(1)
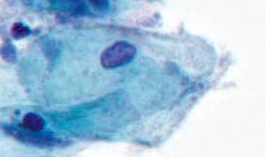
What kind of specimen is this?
Gynecologic cytology (Pap test).
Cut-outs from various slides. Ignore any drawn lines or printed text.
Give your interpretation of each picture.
This shows intermediate squamous cell(s).
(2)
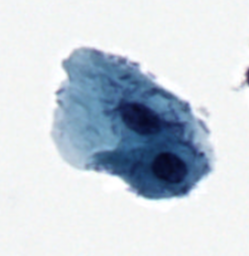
Intermediate squamous cell(s). Category: normal cellular component.
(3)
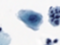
The finding here is squamous metaplasia.
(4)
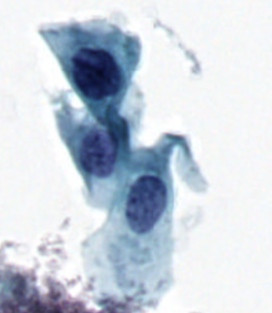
Seen here: low-grade squamous intraepithelial lesion (LSIL) (category: epithelial cell abnormality, squamous).
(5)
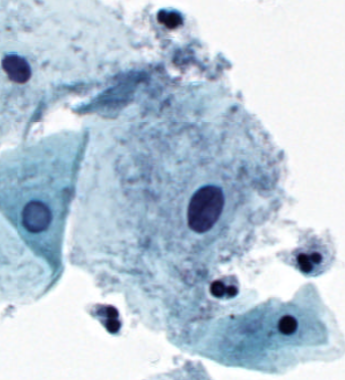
Interpretation: intermediate squamous cell(s).